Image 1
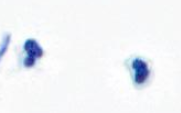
Gynecologic cytology (Pap test).
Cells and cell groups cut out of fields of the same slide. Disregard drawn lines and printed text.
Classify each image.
The finding here is polymorphonuclear neutrophil(s).
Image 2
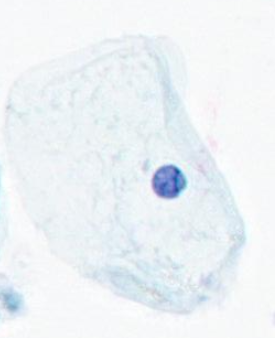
Intermediate squamous cell(s).
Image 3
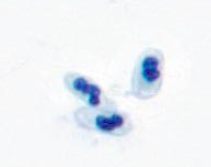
Read as polymorphonuclear neutrophil(s).
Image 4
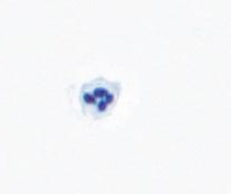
This shows polymorphonuclear neutrophil(s).